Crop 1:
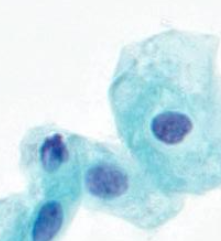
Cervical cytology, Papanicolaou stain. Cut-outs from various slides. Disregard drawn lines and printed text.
Finding: intermediate squamous cell(s)
Category: normal cellular component
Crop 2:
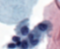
Finding: endocervical glandular cell(s)
Category: normal cellular component
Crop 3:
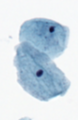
Finding: superficial squamous cell(s)
Category: normal cellular component
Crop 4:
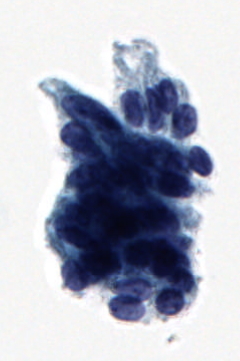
Finding: HSIL
Category: epithelial cell abnormality, squamous